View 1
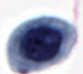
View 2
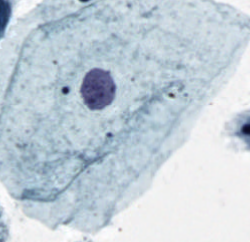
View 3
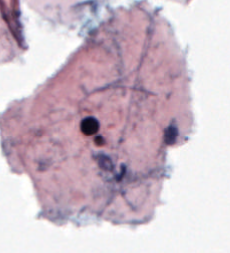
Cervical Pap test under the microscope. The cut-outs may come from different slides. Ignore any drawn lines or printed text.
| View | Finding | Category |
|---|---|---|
| 1 | high-grade squamous intraepithelial lesion (HSIL) | epithelial cell abnormality, squamous |
| 2 | intermediate squamous cell(s) | normal cellular component |
| 3 | superficial squamous cell(s) | normal cellular component |